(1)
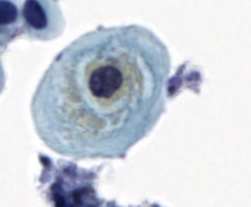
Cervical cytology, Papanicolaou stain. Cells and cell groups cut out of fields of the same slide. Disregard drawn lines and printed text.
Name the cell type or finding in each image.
This shows parabasal cell(s).
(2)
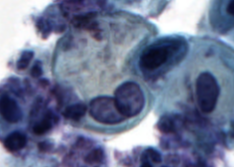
Interpretation: ASC-H.
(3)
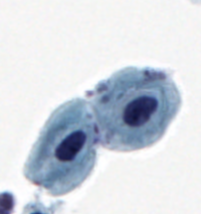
Read as ASC-H.
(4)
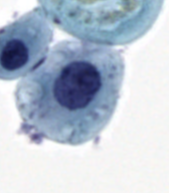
Interpretation: HSIL.
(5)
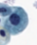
Seen here: ASC-H (category: epithelial cell abnormality, squamous).